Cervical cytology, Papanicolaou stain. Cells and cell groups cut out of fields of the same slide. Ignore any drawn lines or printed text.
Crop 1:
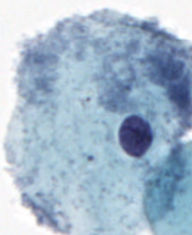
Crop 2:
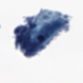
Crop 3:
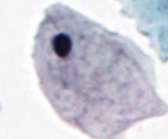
Crop 1: Gardnerella vaginalis
Crop 2: Gardnerella vaginalis
Crop 3: superficial squamous cell(s)